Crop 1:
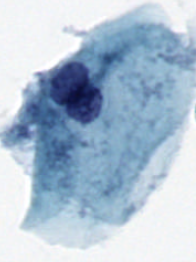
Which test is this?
Pap test, light microscopy.
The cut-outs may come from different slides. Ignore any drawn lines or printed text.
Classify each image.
The finding here is intermediate squamous cell(s).
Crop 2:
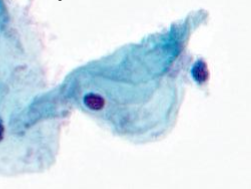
This shows superficial squamous cell(s).
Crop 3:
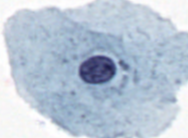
Intermediate squamous cell(s). Category: normal cellular component.